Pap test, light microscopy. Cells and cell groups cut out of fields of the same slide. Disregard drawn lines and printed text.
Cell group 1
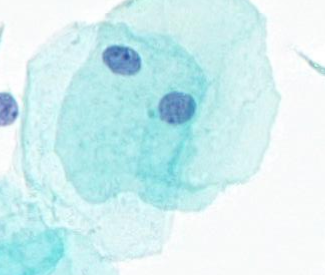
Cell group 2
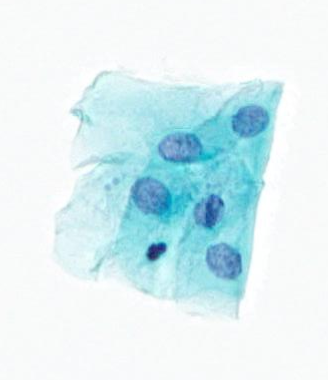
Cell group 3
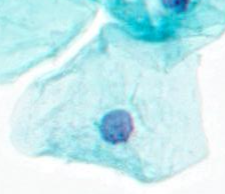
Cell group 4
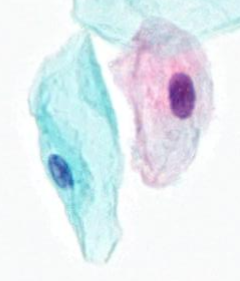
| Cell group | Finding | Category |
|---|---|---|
| 1 | intermediate squamous cell(s) | normal cellular component |
| 2 | intermediate squamous cell(s) | normal cellular component |
| 3 | intermediate squamous cell(s) | normal cellular component |
| 4 | superficial squamous cell(s) | normal cellular component |